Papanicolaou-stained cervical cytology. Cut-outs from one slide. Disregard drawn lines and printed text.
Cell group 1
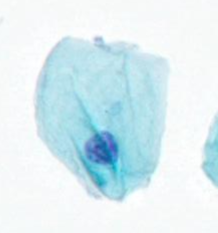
The finding here is intermediate squamous cell(s).
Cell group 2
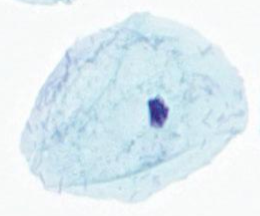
The finding here is superficial squamous cell(s).
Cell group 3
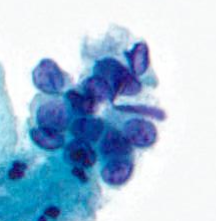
Seen here: endocervical glandular cell(s) (category: normal cellular component).